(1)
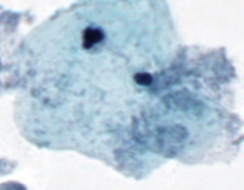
Gynecologic cytology (Pap test).
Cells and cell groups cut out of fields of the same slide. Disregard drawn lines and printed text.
The finding here is superficial squamous cell(s).
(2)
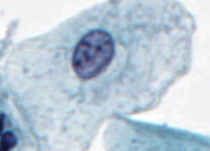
Intermediate squamous cell(s).
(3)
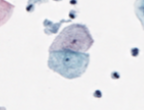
Superficial squamous cell(s).
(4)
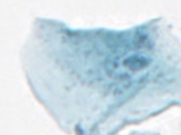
Superficial squamous cell(s).
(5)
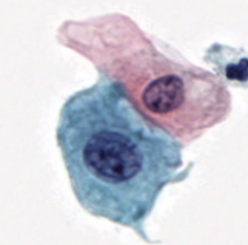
Squamous metaplasia. Category: non-neoplastic finding.